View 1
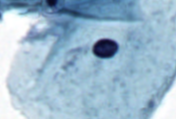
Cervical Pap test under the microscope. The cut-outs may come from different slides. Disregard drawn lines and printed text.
{"finding": "superficial squamous cell(s)", "category": "normal cellular component"}
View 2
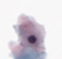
{"finding": "keratotic change", "category": "non-neoplastic finding"}
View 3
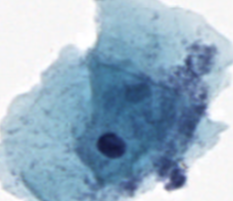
{"finding": "superficial squamous cell(s)", "category": "normal cellular component"}
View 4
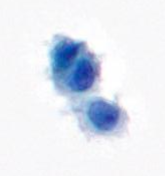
{"finding": "HSIL", "category": "epithelial cell abnormality, squamous"}
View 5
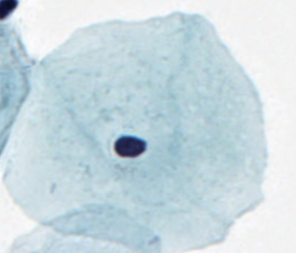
{"finding": "superficial squamous cell(s)", "category": "normal cellular component"}
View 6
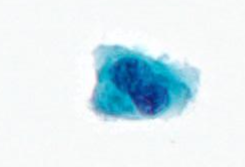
{"finding": "ASC-US", "category": "epithelial cell abnormality, squamous"}
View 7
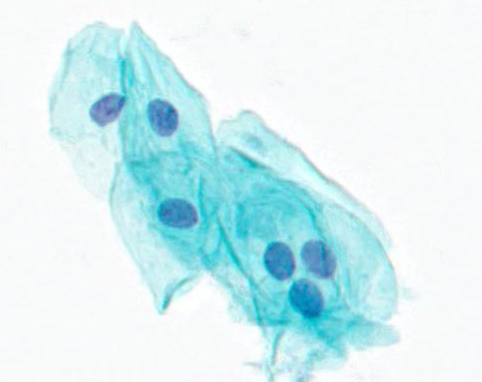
{"finding": "intermediate squamous cell(s)", "category": "normal cellular component"}
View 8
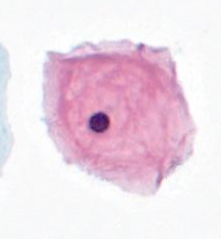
{"finding": "superficial squamous cell(s)", "category": "normal cellular component"}